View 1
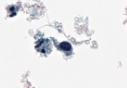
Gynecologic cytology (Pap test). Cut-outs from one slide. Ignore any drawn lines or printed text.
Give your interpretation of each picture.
Atypical glandular cells, not otherwise specified (AGC-NOS).
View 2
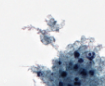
Read as fungal organisms morphologically consistent with Candida spp.
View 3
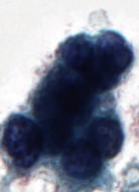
Adenocarcinoma, NOS.
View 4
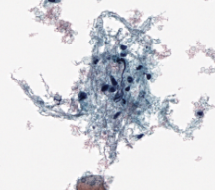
The finding here is fungal organisms morphologically consistent with Candida spp.